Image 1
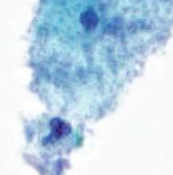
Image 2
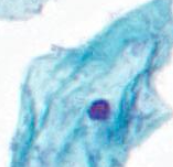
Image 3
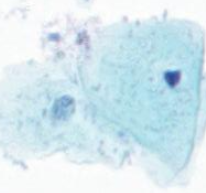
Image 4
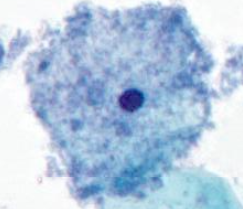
Cervical cytology, Papanicolaou stain.
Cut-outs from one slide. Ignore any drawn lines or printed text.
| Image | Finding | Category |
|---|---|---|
| 1 | shift in flora suggestive of bacterial vaginosis | organism |
| 2 | superficial squamous cell(s) | normal cellular component |
| 3 | superficial squamous cell(s) | normal cellular component |
| 4 | shift in flora suggestive of bacterial vaginosis | organism |